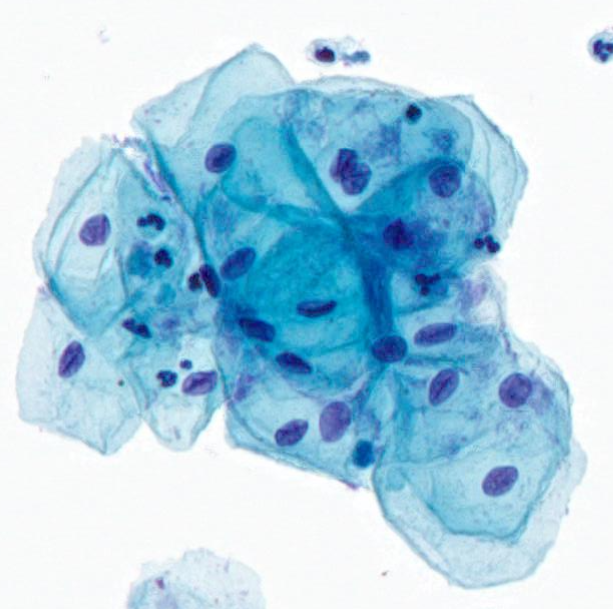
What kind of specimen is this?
Papanicolaou-stained cervical cytology.
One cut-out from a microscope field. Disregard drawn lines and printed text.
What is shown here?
Interpretation: intermediate squamous cell(s).